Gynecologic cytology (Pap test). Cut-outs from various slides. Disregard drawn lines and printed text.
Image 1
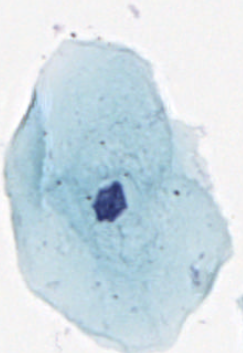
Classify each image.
Read as intermediate squamous cell(s).
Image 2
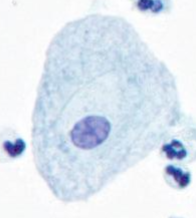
Intermediate squamous cell(s). Category: normal cellular component.
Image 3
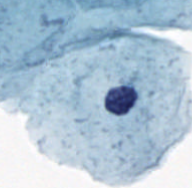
Intermediate squamous cell(s).
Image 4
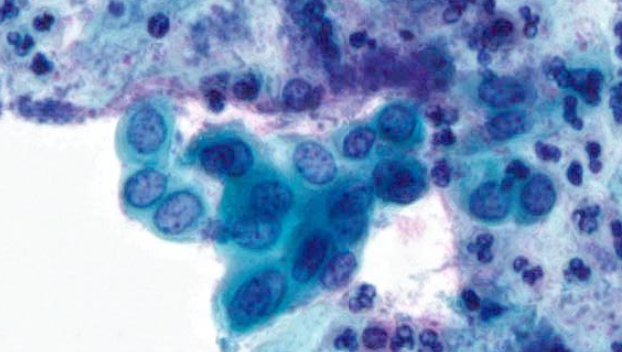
High-grade squamous intraepithelial lesion (HSIL).
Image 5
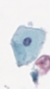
Seen here: intermediate squamous cell(s) (category: normal cellular component).
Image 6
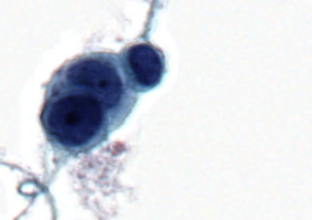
Atypical glandular cells, favor neoplastic (AGC-FN). Category: epithelial cell abnormality, glandular.
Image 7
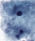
Gardnerella vaginalis. Category: organism.
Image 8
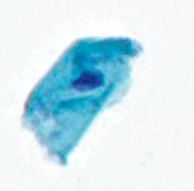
Interpretation: intermediate squamous cell(s).